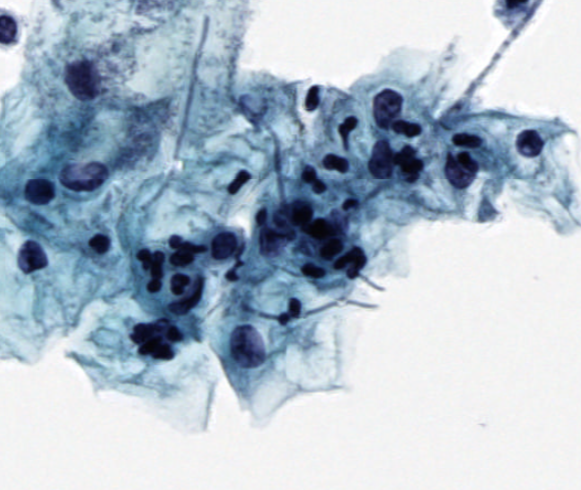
Pap test, light microscopy.
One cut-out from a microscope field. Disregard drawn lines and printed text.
The finding here is Candida spp.